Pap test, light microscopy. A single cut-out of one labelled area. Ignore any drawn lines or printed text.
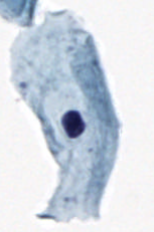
This shows intermediate squamous cell(s).